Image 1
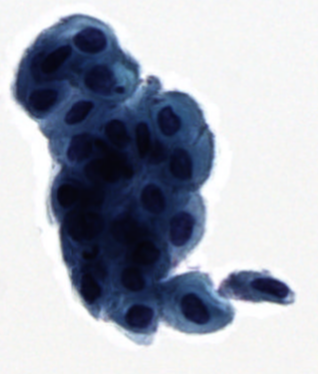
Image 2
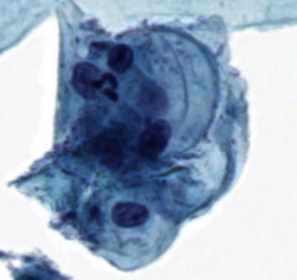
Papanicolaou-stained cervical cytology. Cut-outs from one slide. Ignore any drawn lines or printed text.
Image 1: squamous metaplasia
Image 2: pregnancy-associated change